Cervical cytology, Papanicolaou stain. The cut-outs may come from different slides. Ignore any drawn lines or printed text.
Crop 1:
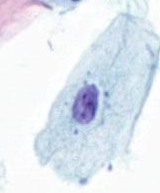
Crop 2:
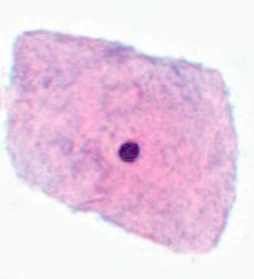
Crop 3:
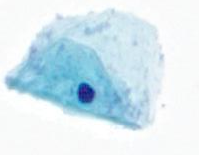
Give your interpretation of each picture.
Crop 1: intermediate squamous cell(s)
Crop 2: superficial squamous cell(s)
Crop 3: intermediate squamous cell(s)